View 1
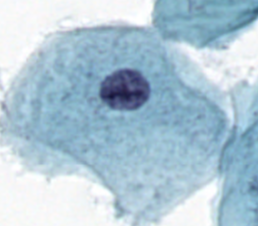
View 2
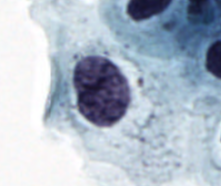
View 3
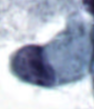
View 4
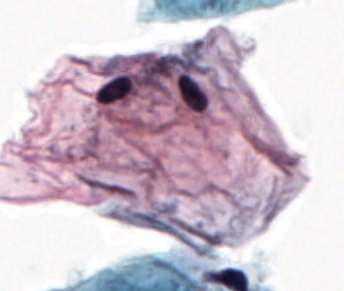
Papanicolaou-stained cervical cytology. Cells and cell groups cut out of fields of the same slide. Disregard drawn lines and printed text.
View 1: atypical squamous cells of undetermined significance (ASC-US)
View 2: low-grade squamous intraepithelial lesion (LSIL)
View 3: endocervical glandular cell(s)
View 4: superficial squamous cell(s)